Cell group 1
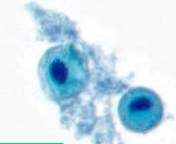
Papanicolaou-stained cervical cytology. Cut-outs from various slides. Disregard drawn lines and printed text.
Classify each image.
Interpretation: squamous metaplasia.
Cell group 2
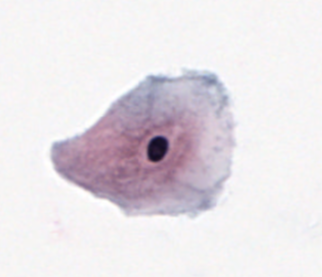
Superficial squamous cell(s). Category: normal cellular component.
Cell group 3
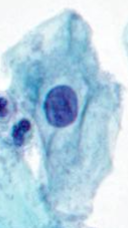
Read as ASC-US.
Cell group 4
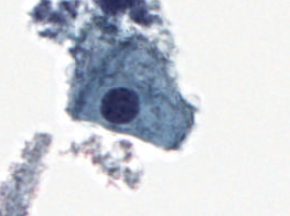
Intermediate squamous cell(s).
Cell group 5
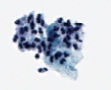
Neutrophil(s).